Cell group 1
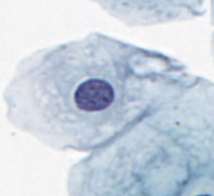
Papanicolaou-stained cervical cytology.
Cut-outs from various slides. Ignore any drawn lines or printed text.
{"finding": "intermediate squamous cell(s)", "category": "normal cellular component"}
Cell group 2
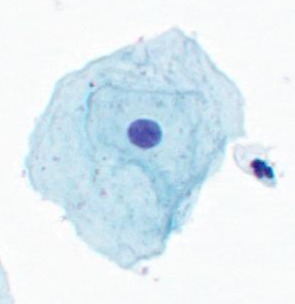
{"finding": "intermediate squamous cell(s)", "category": "normal cellular component"}
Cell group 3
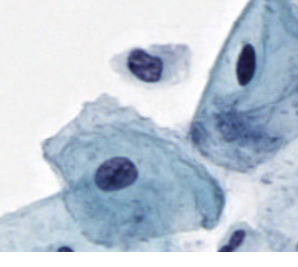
{"finding": "intermediate squamous cell(s)", "category": "normal cellular component"}
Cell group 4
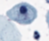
{"finding": "squamous metaplasia", "category": "non-neoplastic finding"}
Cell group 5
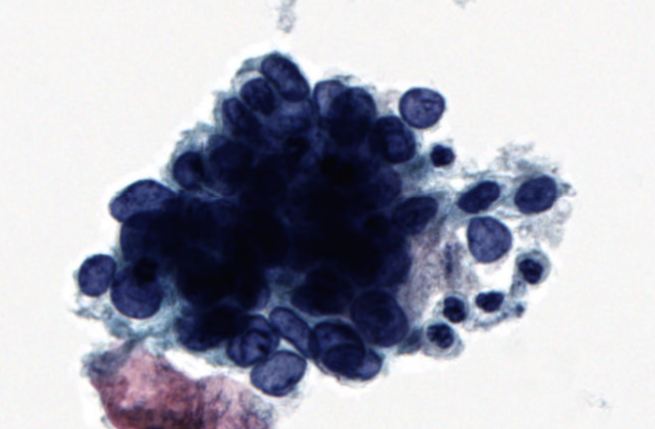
{"finding": "endometrial cells"}
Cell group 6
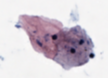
{"finding": "superficial squamous cell(s)", "category": "normal cellular component"}
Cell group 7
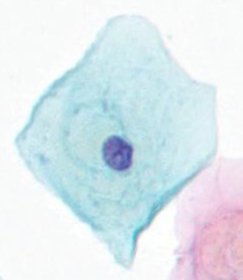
{"finding": "intermediate squamous cell(s)", "category": "normal cellular component"}
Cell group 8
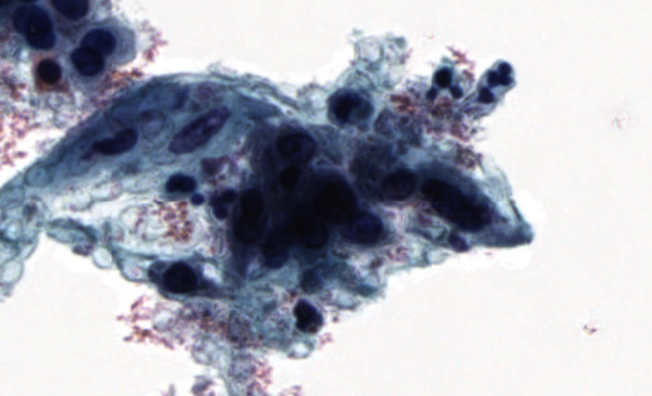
{"finding": "squamous cell carcinoma", "category": "epithelial cell abnormality, squamous"}